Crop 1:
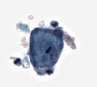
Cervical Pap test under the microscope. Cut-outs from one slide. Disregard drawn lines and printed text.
Read as Gardnerella vaginalis.
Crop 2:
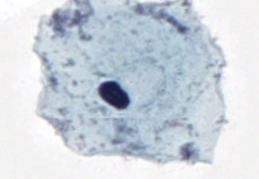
Superficial squamous cell(s). Category: normal cellular component.
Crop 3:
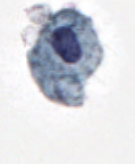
Intermediate squamous cell(s).
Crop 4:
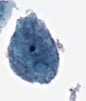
Seen here: Gardnerella vaginalis (category: organism).
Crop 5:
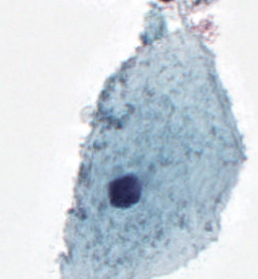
Read as intermediate squamous cell(s).